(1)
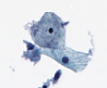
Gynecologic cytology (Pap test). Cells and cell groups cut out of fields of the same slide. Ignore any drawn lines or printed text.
Finding: Gardnerella vaginalis
Category: organism
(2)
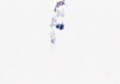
Finding: neutrophil(s)
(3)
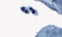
Finding: neutrophil(s)